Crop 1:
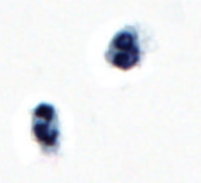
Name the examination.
Cervical cytology, Papanicolaou stain.
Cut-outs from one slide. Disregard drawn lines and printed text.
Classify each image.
Interpretation: neutrophil(s).
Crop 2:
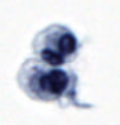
Neutrophil(s).
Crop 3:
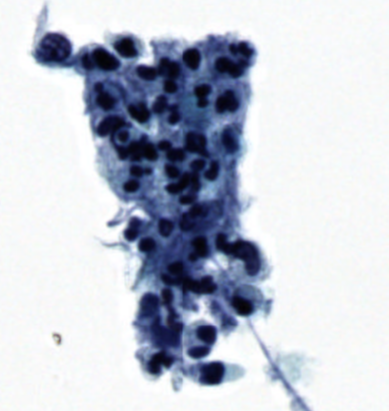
Neutrophil(s).
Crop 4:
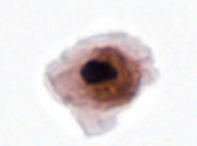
The finding here is keratotic change.
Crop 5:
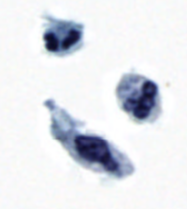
Neutrophil(s).